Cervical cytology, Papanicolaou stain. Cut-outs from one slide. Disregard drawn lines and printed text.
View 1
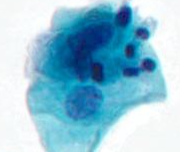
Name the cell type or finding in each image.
Interpretation: squamous metaplasia.
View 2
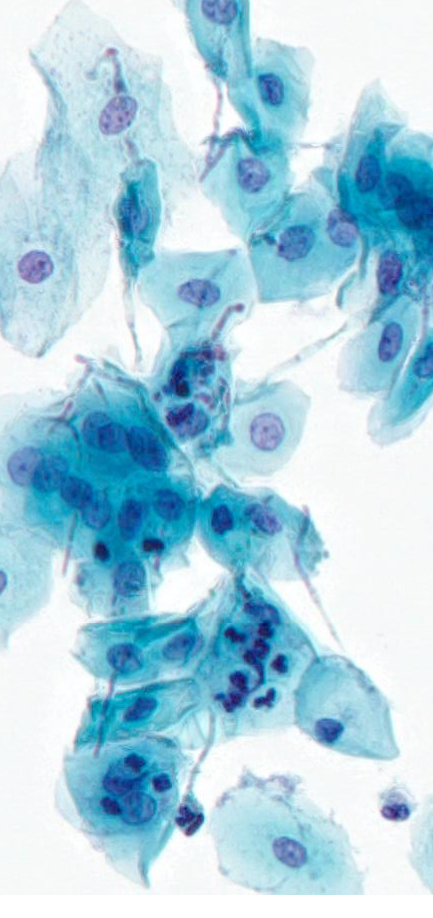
Read as fungal organisms morphologically consistent with Candida spp.
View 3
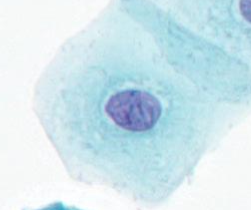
Intermediate squamous cell(s).
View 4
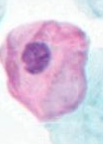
Seen here: keratotic change (category: non-neoplastic finding).